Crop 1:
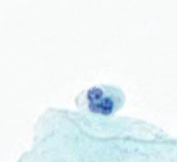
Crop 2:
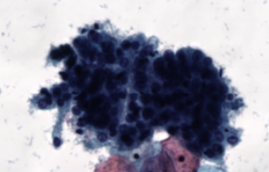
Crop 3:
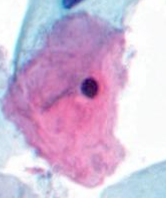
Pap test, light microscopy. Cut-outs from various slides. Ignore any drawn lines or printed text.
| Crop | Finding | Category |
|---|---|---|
| 1 | neutrophil(s) | - |
| 2 | atypical glandular cells, favor neoplastic | epithelial cell abnormality, glandular |
| 3 | superficial squamous cell(s) | normal cellular component |